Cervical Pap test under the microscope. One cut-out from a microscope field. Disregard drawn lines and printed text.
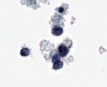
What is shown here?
Read as atypical squamous cells, cannot exclude HSIL (ASC-H).